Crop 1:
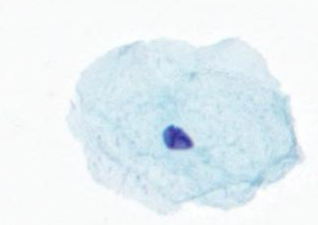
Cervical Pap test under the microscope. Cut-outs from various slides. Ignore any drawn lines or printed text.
Interpretation: intermediate squamous cell(s).
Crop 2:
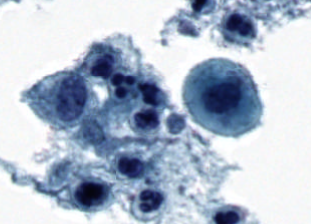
Parabasal cell(s).
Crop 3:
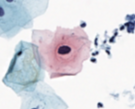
Atypical squamous cells of undetermined significance (ASC-US). Category: epithelial cell abnormality, squamous.
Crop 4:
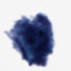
Gardnerella vaginalis (shift in flora suggestive of bacterial vaginosis). Category: organism.
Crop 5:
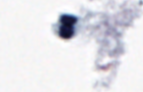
The finding here is neutrophil(s).
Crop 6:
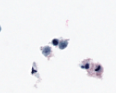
Seen here: Trichomonas vaginalis (category: organism).
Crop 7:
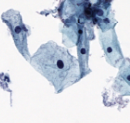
Intermediate squamous cell(s). Category: normal cellular component.
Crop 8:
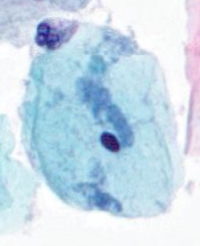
The finding here is intermediate squamous cell(s).